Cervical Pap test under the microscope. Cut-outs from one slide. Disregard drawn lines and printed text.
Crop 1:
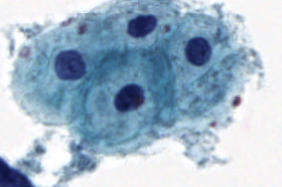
Finding: intermediate squamous cell(s)
Category: normal cellular component
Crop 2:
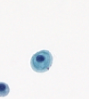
Finding: parabasal cell(s)
Category: normal cellular component
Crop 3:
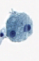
Finding: intermediate squamous cell(s)
Category: normal cellular component
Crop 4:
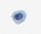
Finding: parabasal cell(s)
Category: normal cellular component
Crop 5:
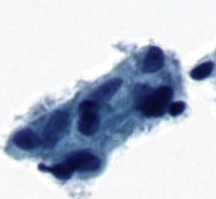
Finding: parabasal cell(s)
Category: normal cellular component
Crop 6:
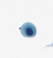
Finding: parabasal cell(s)
Category: normal cellular component
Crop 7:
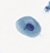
Finding: parabasal cell(s)
Category: normal cellular component
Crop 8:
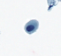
Finding: parabasal cell(s)
Category: normal cellular component